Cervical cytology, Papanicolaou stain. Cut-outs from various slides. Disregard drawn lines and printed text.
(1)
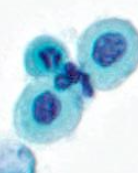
Read as squamous metaplasia.
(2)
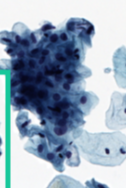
Interpretation: atypical squamous cells of undetermined significance (ASC-US).
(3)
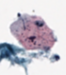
Seen here: superficial squamous cell(s) (category: normal cellular component).